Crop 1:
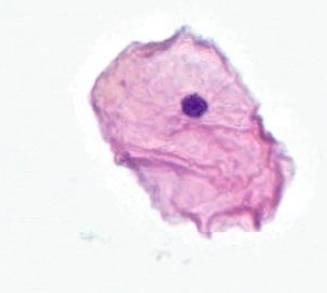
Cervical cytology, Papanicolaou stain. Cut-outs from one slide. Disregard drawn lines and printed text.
Seen here: superficial squamous cell(s) (category: normal cellular component).
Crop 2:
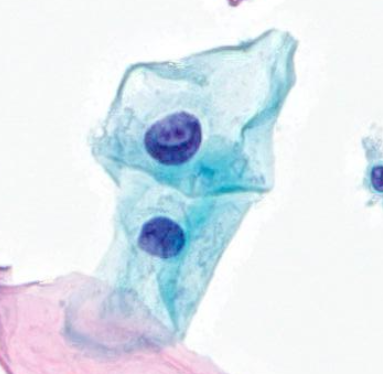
This shows low-grade squamous intraepithelial lesion (LSIL).
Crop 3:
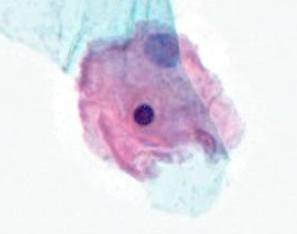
Read as superficial squamous cell(s).